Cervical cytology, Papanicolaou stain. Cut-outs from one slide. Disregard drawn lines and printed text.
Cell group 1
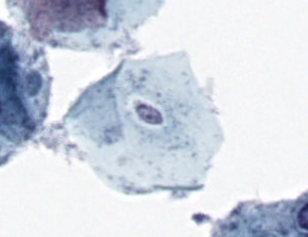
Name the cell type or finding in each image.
Squamous cell(s) with a perinuclear halo.
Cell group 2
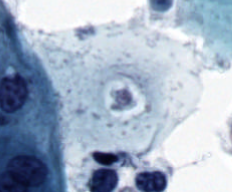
Squamous cell(s) with a perinuclear halo.
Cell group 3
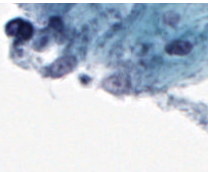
This shows Trichomonas vaginalis.